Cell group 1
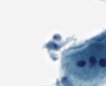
Pap test, light microscopy.
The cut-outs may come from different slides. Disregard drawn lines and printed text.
Read as Trichomonas vaginalis.
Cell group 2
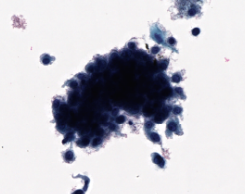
Read as ASC-H.
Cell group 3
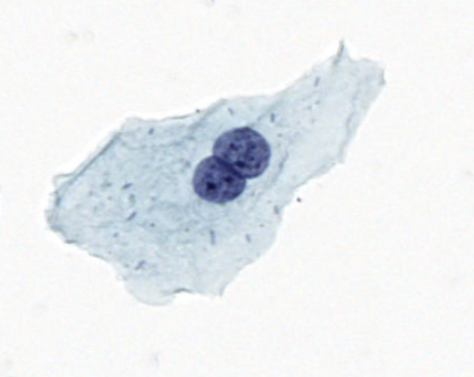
Seen here: ASC-US (category: epithelial cell abnormality, squamous).
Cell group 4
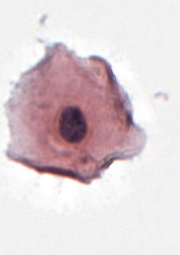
The finding here is superficial squamous cell(s).
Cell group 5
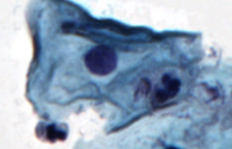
Intermediate squamous cell(s).